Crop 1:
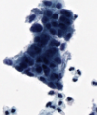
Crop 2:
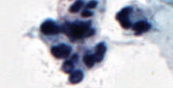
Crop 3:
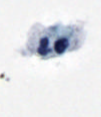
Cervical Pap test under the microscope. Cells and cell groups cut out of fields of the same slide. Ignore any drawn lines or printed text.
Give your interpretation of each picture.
Crop 1: atypical glandular cells, favor neoplastic
Crop 2: neutrophil(s)
Crop 3: neutrophil(s)